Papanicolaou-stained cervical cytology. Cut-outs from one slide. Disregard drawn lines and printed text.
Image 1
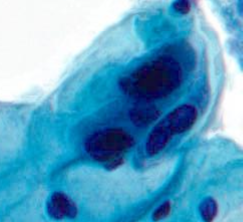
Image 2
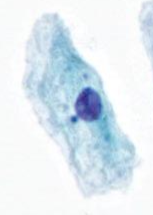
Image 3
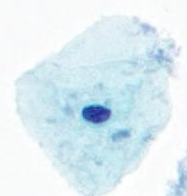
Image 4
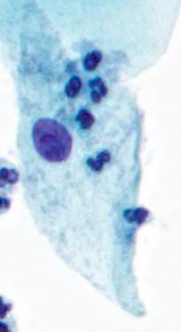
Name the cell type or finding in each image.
Image 1: low-grade squamous intraepithelial lesion (LSIL)
Image 2: intermediate squamous cell(s)
Image 3: superficial squamous cell(s)
Image 4: intermediate squamous cell(s)